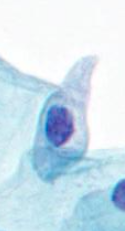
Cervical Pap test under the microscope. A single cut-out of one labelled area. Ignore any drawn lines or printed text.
{"finding": "squamous metaplasia", "category": "non-neoplastic finding"}